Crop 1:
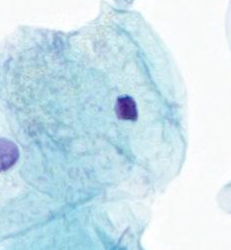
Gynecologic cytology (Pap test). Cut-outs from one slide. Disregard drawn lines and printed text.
This shows atypical squamous cells of undetermined significance (ASC-US).
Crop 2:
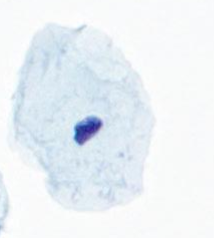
Interpretation: atypical squamous cells of undetermined significance (ASC-US).
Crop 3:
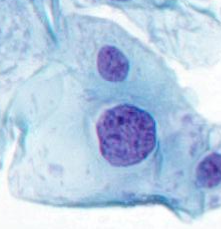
Read as low-grade squamous intraepithelial lesion (LSIL).
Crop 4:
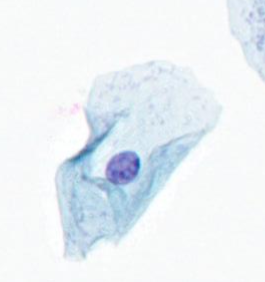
This shows atypical squamous cells of undetermined significance (ASC-US).